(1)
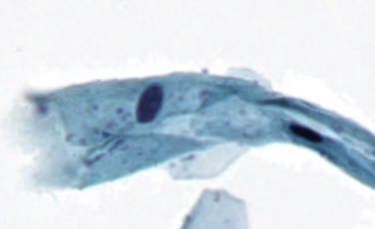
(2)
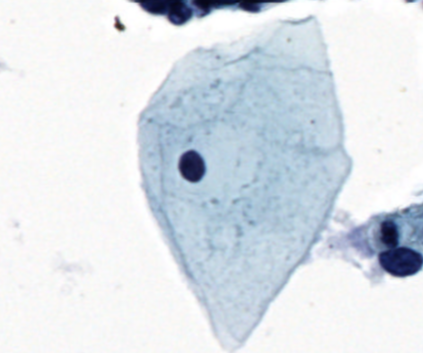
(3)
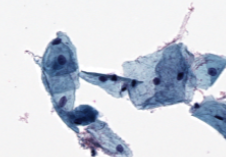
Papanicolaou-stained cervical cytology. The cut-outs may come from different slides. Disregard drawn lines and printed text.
Image 1: superficial squamous cell(s)
Image 2: superficial squamous cell(s)
Image 3: intermediate squamous cell(s)